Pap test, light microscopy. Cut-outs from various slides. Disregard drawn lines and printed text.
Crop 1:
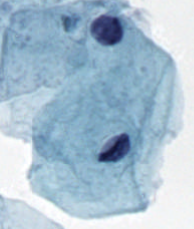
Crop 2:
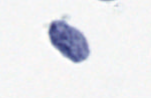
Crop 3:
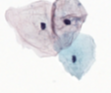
Crop 1: intermediate squamous cell(s)
Crop 2: lymphocyte(s)
Crop 3: superficial squamous cell(s)